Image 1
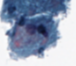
Gynecologic cytology (Pap test).
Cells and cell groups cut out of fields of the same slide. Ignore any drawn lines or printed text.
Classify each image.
Gardnerella vaginalis.
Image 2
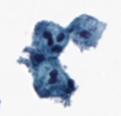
Interpretation: squamous metaplasia.
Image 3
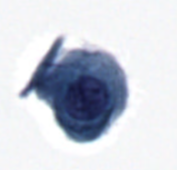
This shows squamous metaplasia.
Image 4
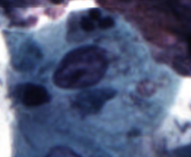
Seen here: ASC-US (category: epithelial cell abnormality, squamous).
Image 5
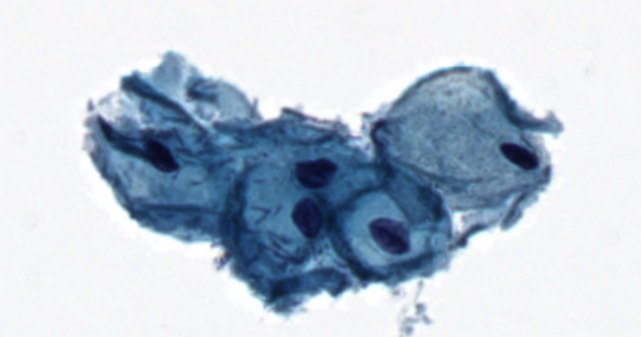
This shows intermediate squamous cell(s).